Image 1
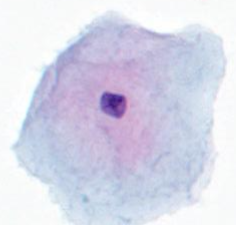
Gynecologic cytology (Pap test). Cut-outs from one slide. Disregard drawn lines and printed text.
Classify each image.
This shows superficial squamous cell(s).
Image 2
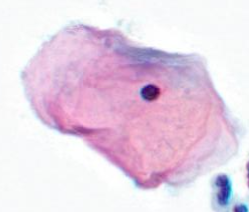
Seen here: superficial squamous cell(s) (category: normal cellular component).
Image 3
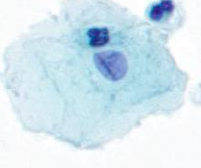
Seen here: intermediate squamous cell(s) (category: normal cellular component).
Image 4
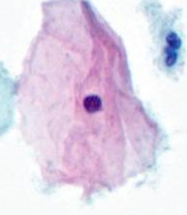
Seen here: superficial squamous cell(s) (category: normal cellular component).
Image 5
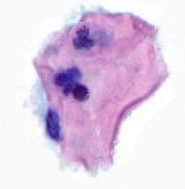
Seen here: superficial squamous cell(s) (category: normal cellular component).